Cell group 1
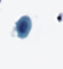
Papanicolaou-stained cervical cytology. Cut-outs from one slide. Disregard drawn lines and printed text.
This shows squamous metaplasia.
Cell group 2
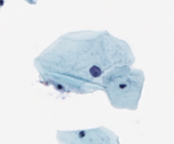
Interpretation: intermediate squamous cell(s).
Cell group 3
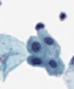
Squamous metaplasia.
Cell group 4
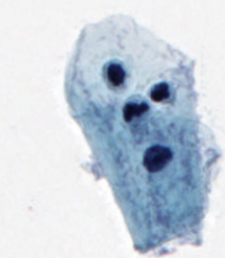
Intermediate squamous cell(s).
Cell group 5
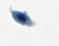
Squamous metaplasia.